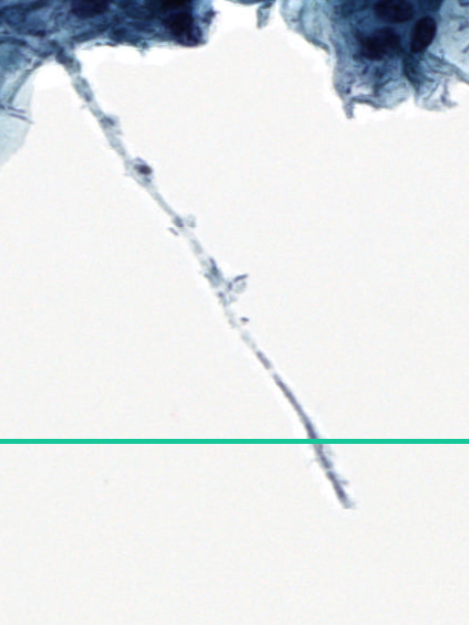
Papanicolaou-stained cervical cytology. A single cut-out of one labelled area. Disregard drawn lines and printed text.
Seen here: Candida spp. (category: organism).